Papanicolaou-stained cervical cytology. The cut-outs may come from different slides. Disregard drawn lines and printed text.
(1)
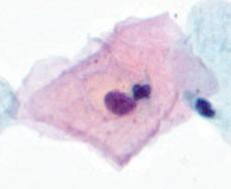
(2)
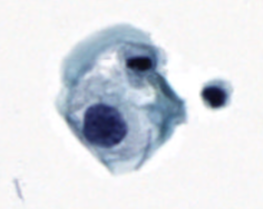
Image 1: superficial squamous cell(s)
Image 2: low-grade squamous intraepithelial lesion (LSIL)